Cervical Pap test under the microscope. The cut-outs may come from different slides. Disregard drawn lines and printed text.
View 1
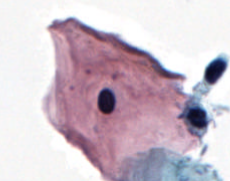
Finding: superficial squamous cell(s)
Category: normal cellular component
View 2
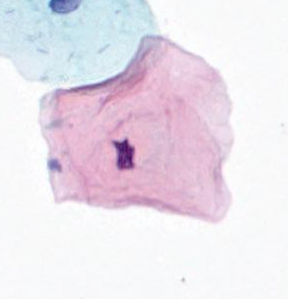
Finding: superficial squamous cell(s)
Category: normal cellular component
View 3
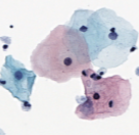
Finding: superficial squamous cell(s)
Category: normal cellular component